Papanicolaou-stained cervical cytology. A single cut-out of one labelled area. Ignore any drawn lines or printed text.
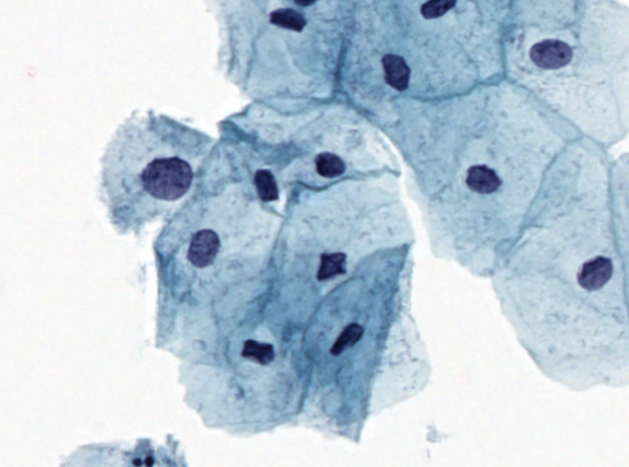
{"finding": "ASC-US", "category": "epithelial cell abnormality, squamous"}